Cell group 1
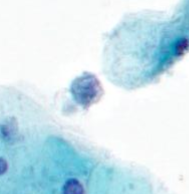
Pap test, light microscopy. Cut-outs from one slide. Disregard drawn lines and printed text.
Finding: Trichomonas vaginalis
Category: organism
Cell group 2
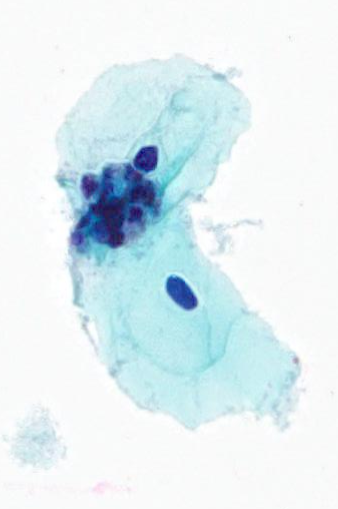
Finding: superficial squamous cell(s)
Category: normal cellular component
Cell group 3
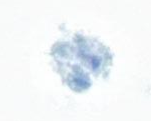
Finding: Trichomonas vaginalis
Category: organism
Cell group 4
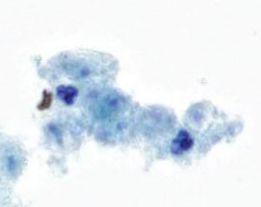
Finding: Trichomonas vaginalis
Category: organism
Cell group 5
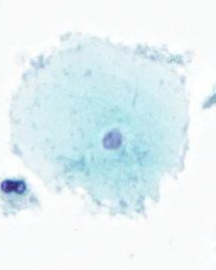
Finding: intermediate squamous cell(s)
Category: normal cellular component
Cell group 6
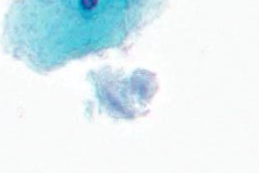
Finding: Trichomonas vaginalis
Category: organism
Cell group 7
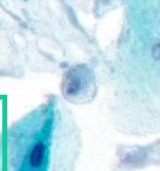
Finding: Trichomonas vaginalis
Category: organism
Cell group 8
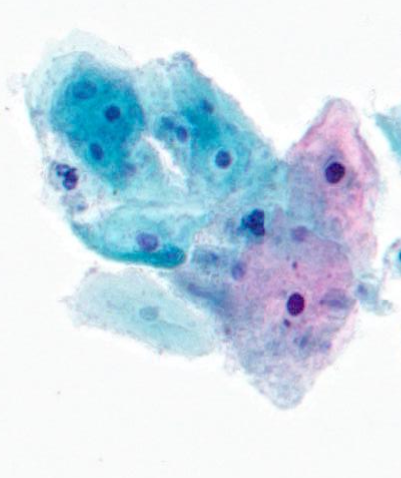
Finding: superficial squamous cell(s)
Category: normal cellular component